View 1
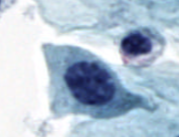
Cervical Pap test under the microscope.
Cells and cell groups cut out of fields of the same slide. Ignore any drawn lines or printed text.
The finding here is squamous metaplasia.
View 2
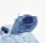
Read as squamous metaplasia.
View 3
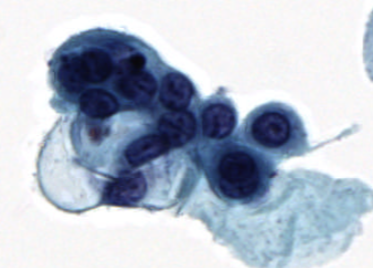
Interpretation: ASC-H.
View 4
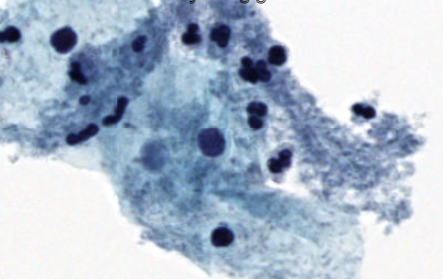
Seen here: shift in flora suggestive of bacterial vaginosis (category: organism).
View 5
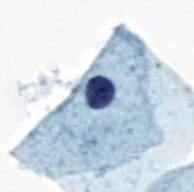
Intermediate squamous cell(s).